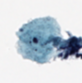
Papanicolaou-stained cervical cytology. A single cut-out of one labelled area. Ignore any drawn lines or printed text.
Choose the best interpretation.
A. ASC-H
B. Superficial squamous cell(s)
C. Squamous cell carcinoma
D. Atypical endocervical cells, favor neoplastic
B. Superficial squamous cell(s)